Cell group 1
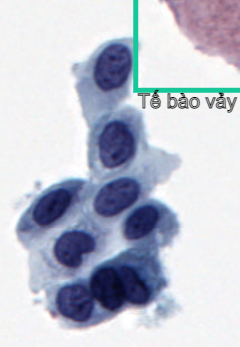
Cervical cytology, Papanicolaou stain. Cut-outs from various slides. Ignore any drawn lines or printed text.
Finding: HSIL
Category: epithelial cell abnormality, squamous
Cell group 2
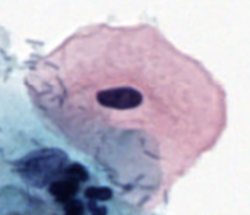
Finding: superficial squamous cell(s)
Category: normal cellular component
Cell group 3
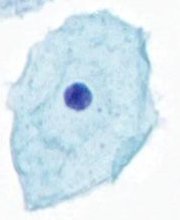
Finding: intermediate squamous cell(s)
Category: normal cellular component
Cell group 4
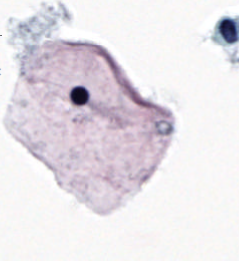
Finding: superficial squamous cell(s)
Category: normal cellular component